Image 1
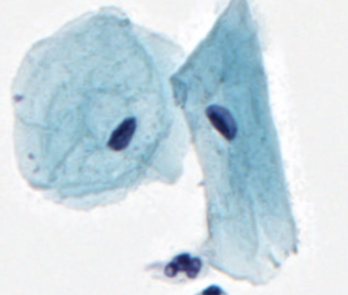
Gynecologic cytology (Pap test).
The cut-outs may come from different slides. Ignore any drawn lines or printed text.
{"finding": "superficial squamous cell(s)", "category": "normal cellular component"}
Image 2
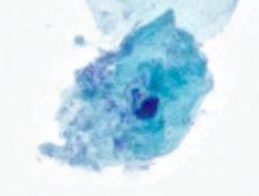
{"finding": "superficial squamous cell(s)", "category": "normal cellular component"}
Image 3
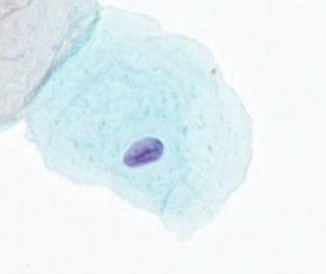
{"finding": "intermediate squamous cell(s)", "category": "normal cellular component"}
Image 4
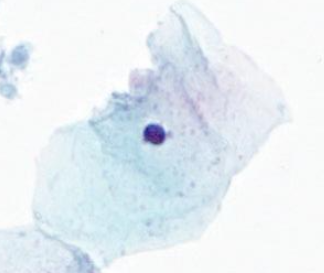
{"finding": "superficial squamous cell(s)", "category": "normal cellular component"}